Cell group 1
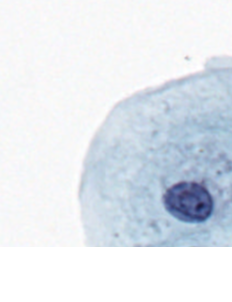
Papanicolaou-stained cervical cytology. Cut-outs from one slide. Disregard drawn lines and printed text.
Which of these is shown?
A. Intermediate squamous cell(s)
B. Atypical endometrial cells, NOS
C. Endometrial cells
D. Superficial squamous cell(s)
A. Intermediate squamous cell(s)
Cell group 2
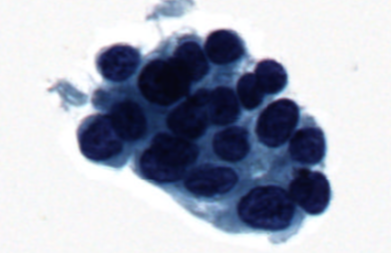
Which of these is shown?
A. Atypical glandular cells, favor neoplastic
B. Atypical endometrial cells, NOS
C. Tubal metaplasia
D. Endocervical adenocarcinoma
D. Endocervical adenocarcinoma
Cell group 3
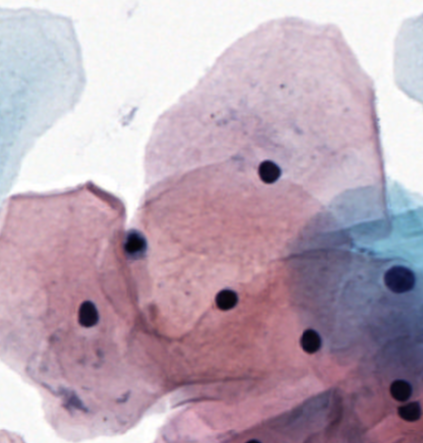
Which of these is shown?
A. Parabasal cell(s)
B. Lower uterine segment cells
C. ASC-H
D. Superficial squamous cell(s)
D. Superficial squamous cell(s)